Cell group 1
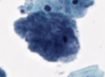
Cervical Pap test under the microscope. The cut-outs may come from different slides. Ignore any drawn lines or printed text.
Interpretation: shift in flora suggestive of bacterial vaginosis.
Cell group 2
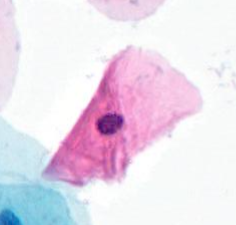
Interpretation: superficial squamous cell(s).
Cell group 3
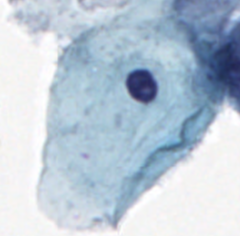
The finding here is intermediate squamous cell(s).
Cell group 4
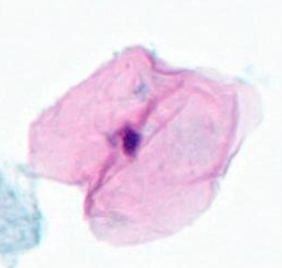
Seen here: superficial squamous cell(s) (category: normal cellular component).